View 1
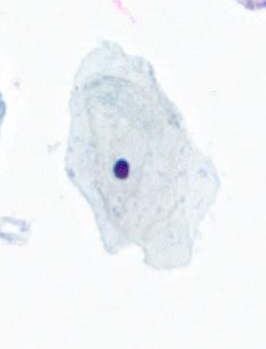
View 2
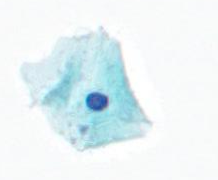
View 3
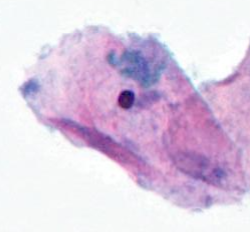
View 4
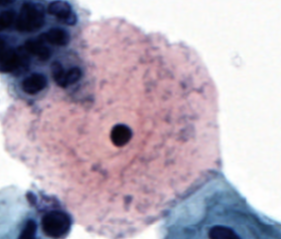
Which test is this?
Papanicolaou-stained cervical cytology.
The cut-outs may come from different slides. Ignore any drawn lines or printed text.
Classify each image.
View 1: superficial squamous cell(s)
View 2: intermediate squamous cell(s)
View 3: superficial squamous cell(s)
View 4: superficial squamous cell(s)